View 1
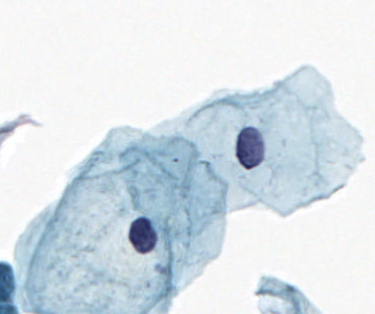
Gynecologic cytology (Pap test).
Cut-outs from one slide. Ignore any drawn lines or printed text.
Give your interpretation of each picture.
Seen here: intermediate squamous cell(s) (category: normal cellular component).
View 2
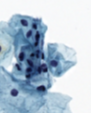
Atypical squamous cells of undetermined significance (ASC-US). Category: epithelial cell abnormality, squamous.
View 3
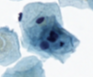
Seen here: atypical squamous cells of undetermined significance (ASC-US) (category: epithelial cell abnormality, squamous).
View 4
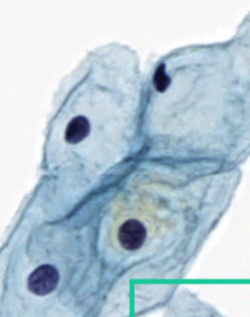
Read as intermediate squamous cell(s).
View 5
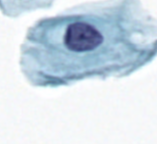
Parabasal cell(s).
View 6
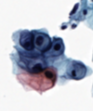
Interpretation: low-grade squamous intraepithelial lesion (LSIL).